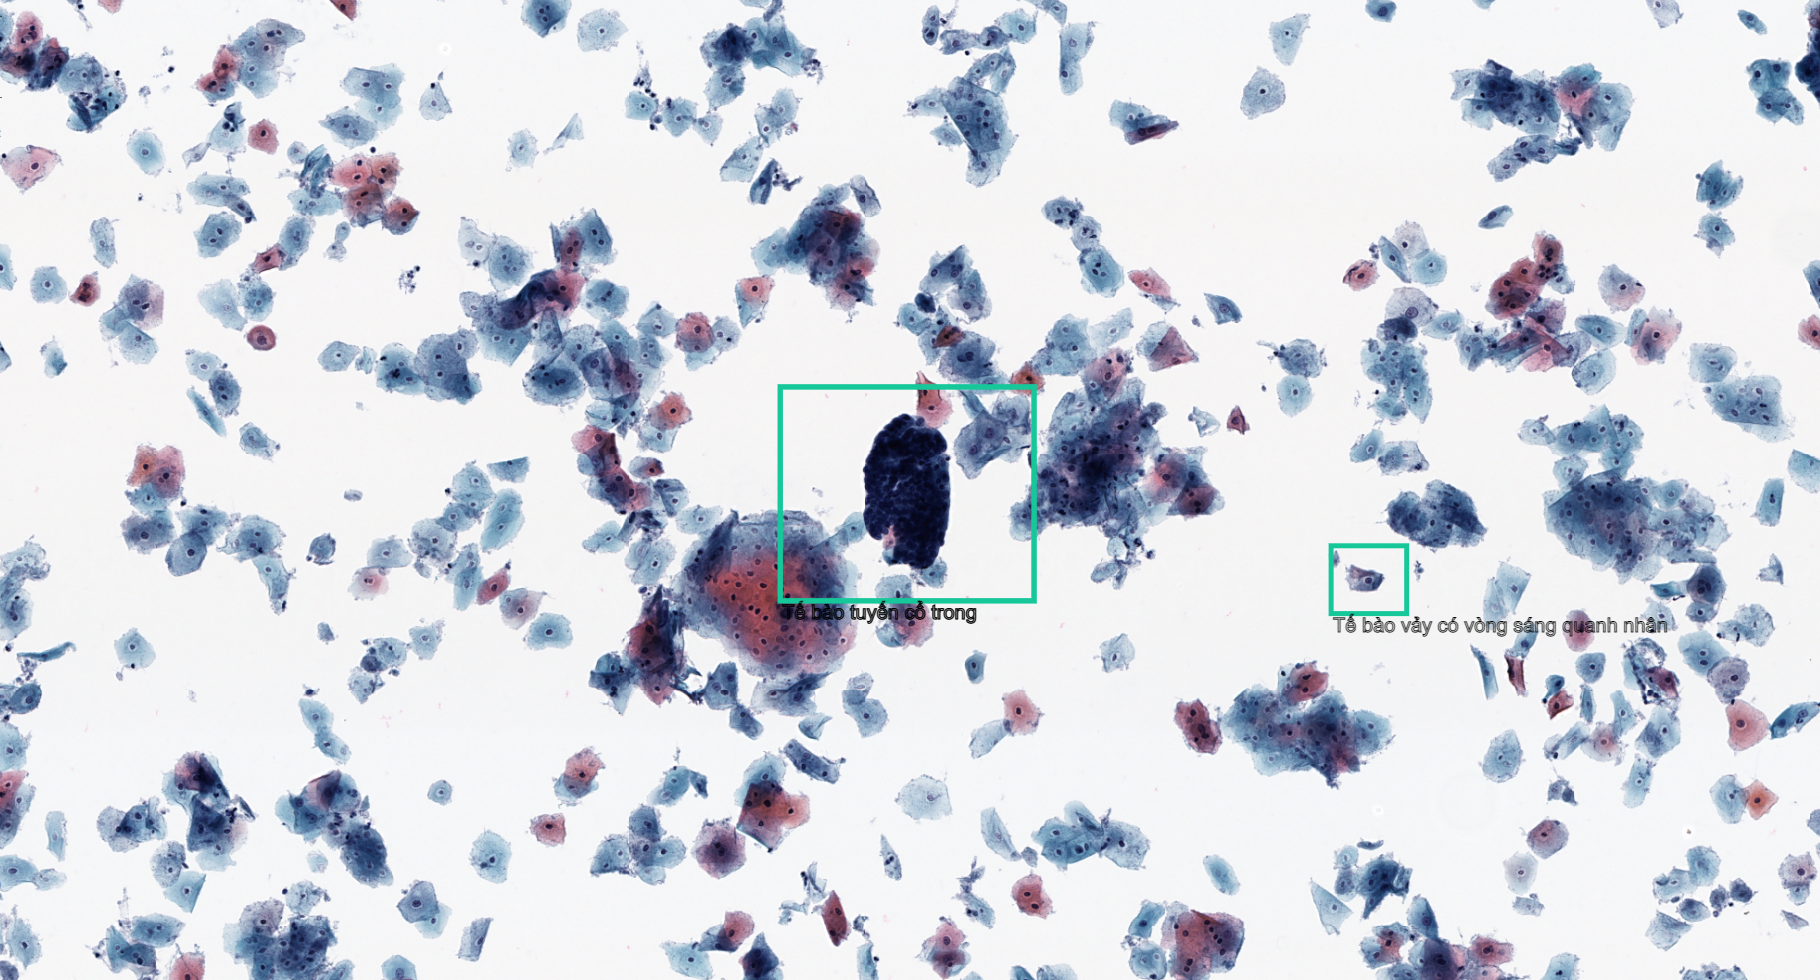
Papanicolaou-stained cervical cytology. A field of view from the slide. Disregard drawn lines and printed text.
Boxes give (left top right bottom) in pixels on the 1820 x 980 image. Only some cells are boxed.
1. Squamous cell(s) with a perinuclear halo: (391 753 485 837)
2. Endometrial cells: (780 387 1034 601)
3. Squamous cell(s) with a perinuclear halo: (1207 48 1313 146)
4. Squamous cell(s) with a perinuclear halo: (1331 546 1407 614)